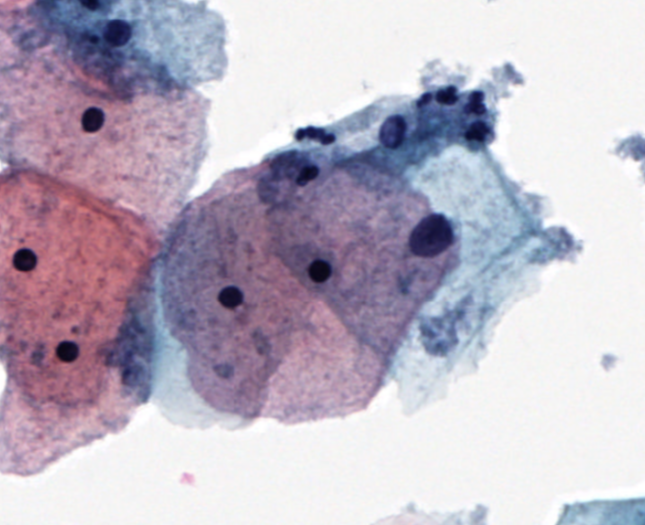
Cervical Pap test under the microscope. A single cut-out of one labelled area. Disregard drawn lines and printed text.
Seen here: Gardnerella vaginalis (category: organism).